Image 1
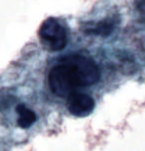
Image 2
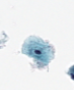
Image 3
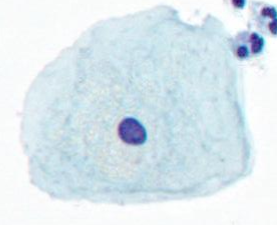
Cervical Pap test under the microscope.
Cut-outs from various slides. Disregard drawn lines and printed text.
Image 1: histiocyte(s)
Image 2: superficial squamous cell(s)
Image 3: intermediate squamous cell(s)